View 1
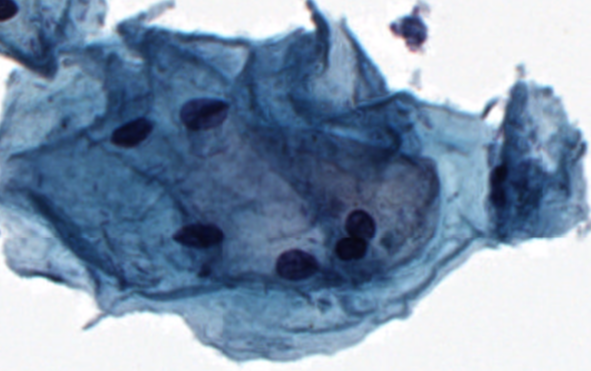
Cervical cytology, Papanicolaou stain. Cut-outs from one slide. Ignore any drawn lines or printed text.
Finding: intermediate squamous cell(s)
Category: normal cellular component
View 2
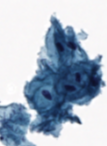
Finding: Gardnerella vaginalis (shift in flora suggestive of bacterial vaginosis)
Category: organism